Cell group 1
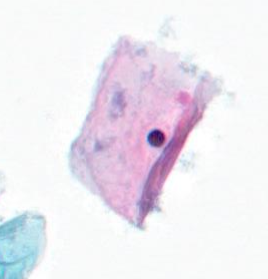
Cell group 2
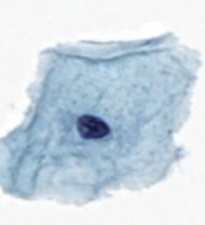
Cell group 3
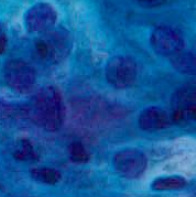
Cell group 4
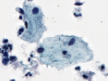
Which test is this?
Pap test, light microscopy.
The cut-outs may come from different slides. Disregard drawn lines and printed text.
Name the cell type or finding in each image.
Cell group 1: superficial squamous cell(s)
Cell group 2: intermediate squamous cell(s)
Cell group 3: intermediate squamous cell(s)
Cell group 4: intermediate squamous cell(s)